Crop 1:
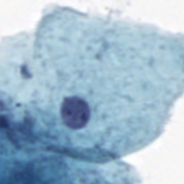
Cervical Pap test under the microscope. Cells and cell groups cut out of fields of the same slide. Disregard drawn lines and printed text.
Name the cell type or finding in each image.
The finding here is intermediate squamous cell(s).
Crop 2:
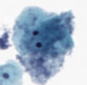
The finding here is Gardnerella vaginalis.